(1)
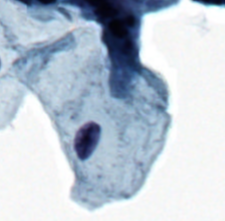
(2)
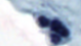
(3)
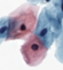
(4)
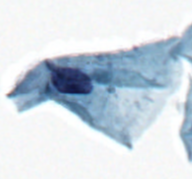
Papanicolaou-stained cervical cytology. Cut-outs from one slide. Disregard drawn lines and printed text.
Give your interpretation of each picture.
Image 1: superficial squamous cell(s)
Image 2: polymorphonuclear neutrophil(s)
Image 3: superficial squamous cell(s)
Image 4: intermediate squamous cell(s)